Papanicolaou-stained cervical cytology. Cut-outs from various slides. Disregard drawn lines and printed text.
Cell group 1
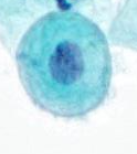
Finding: squamous metaplasia
Category: non-neoplastic finding
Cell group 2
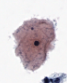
Finding: superficial squamous cell(s)
Category: normal cellular component
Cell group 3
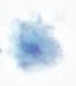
Finding: Trichomonas vaginalis
Category: organism
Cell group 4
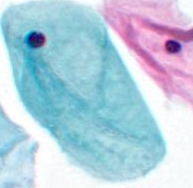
Finding: superficial squamous cell(s)
Category: normal cellular component
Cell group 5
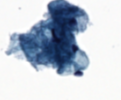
Finding: Gardnerella vaginalis
Category: organism